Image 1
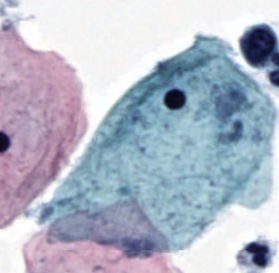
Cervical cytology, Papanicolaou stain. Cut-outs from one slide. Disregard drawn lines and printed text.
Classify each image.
Read as Gardnerella vaginalis.
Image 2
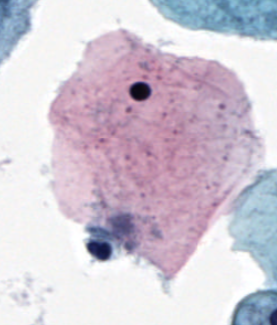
This shows superficial squamous cell(s).
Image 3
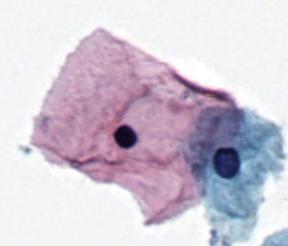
Seen here: superficial squamous cell(s) (category: normal cellular component).
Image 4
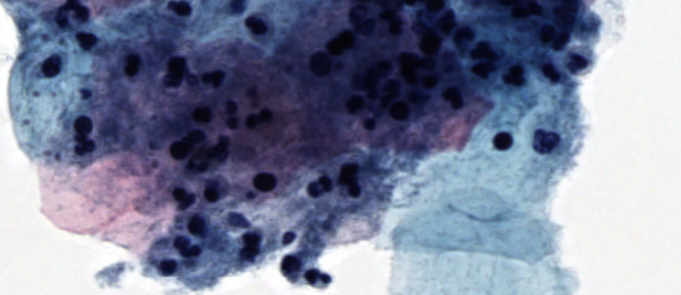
Interpretation: polymorphonuclear neutrophil(s).
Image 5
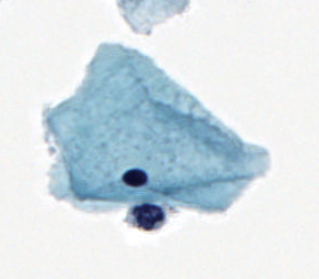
This shows superficial squamous cell(s).
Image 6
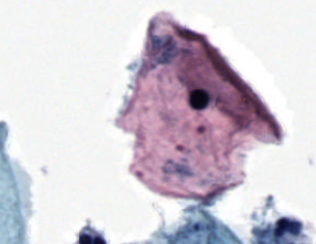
Superficial squamous cell(s).